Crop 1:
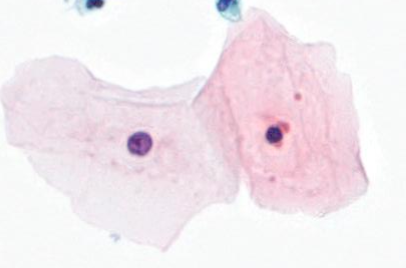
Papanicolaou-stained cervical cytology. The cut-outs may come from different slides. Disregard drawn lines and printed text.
Superficial squamous cell(s).
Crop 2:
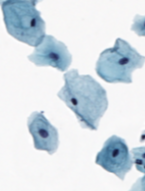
The finding here is intermediate squamous cell(s).
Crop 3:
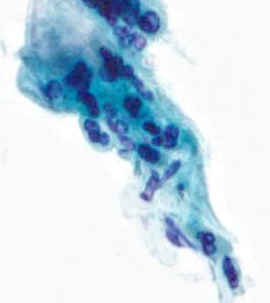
This shows neutrophil(s).